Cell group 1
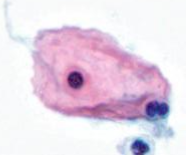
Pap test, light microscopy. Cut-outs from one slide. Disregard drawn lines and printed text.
Seen here: superficial squamous cell(s) (category: normal cellular component).
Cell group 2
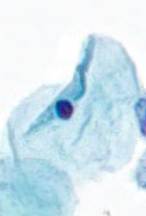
This shows superficial squamous cell(s).
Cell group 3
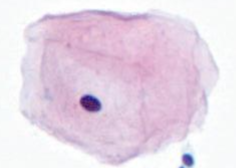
Read as superficial squamous cell(s).
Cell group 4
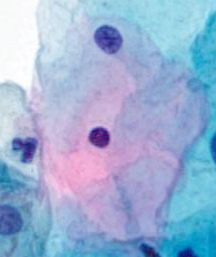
This shows superficial squamous cell(s).
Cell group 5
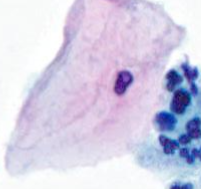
Interpretation: superficial squamous cell(s).